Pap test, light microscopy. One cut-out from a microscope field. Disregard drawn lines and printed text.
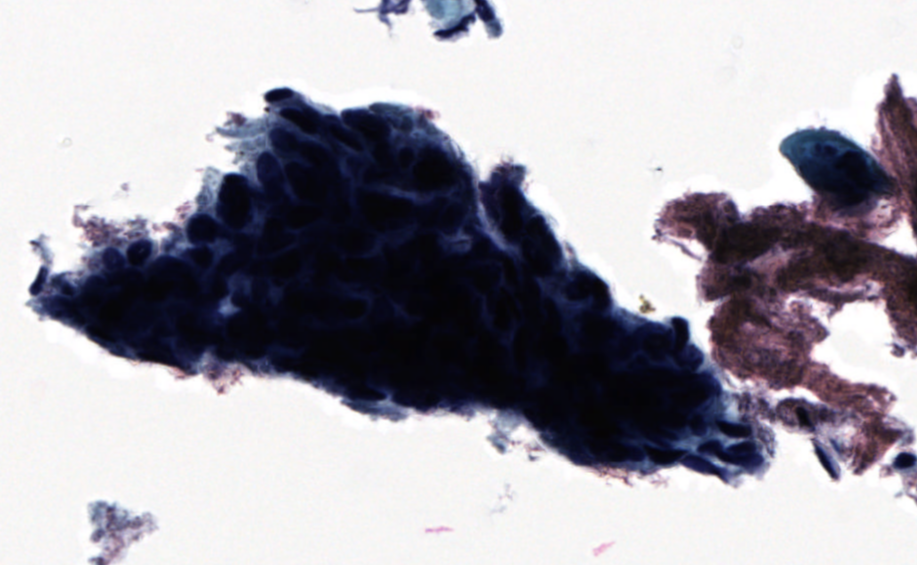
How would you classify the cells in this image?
Squamous metaplasia. Category: non-neoplastic finding.